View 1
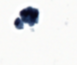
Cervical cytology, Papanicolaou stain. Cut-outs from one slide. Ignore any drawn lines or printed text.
Read as endocervical glandular cell(s).
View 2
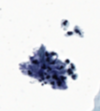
Read as polymorphonuclear neutrophil(s).
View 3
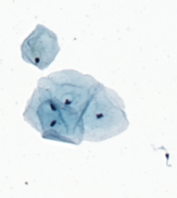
Superficial squamous cell(s). Category: normal cellular component.
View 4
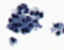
This shows polymorphonuclear neutrophil(s).
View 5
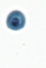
Parabasal cell(s).
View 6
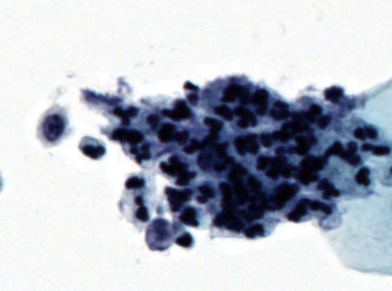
Interpretation: polymorphonuclear neutrophil(s).